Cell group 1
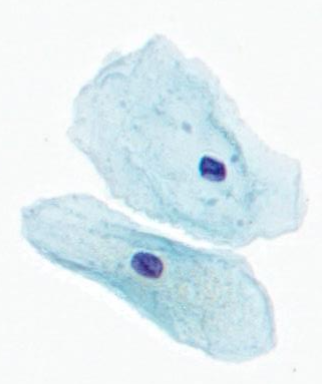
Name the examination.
Gynecologic cytology (Pap test).
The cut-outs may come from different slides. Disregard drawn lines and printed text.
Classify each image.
Intermediate squamous cell(s).
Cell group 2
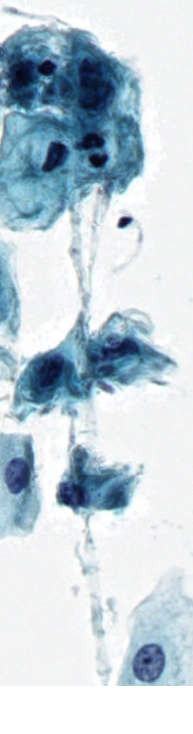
Fungal organisms morphologically consistent with Candida spp.
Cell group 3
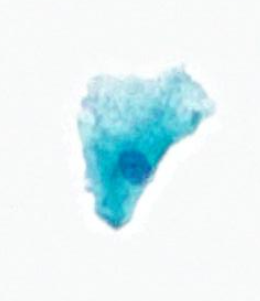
Intermediate squamous cell(s).
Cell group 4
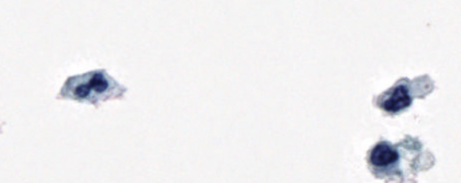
Read as neutrophil(s).